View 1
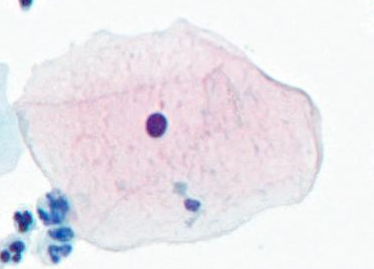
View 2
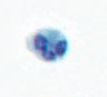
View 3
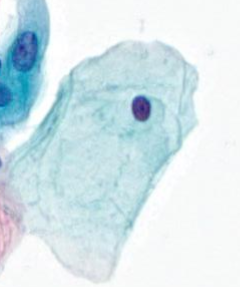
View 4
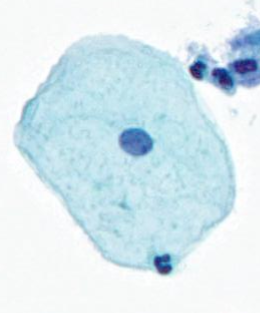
Cervical Pap test under the microscope.
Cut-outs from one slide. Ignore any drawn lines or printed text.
View 1: superficial squamous cell(s)
View 2: polymorphonuclear neutrophil(s)
View 3: superficial squamous cell(s)
View 4: intermediate squamous cell(s)